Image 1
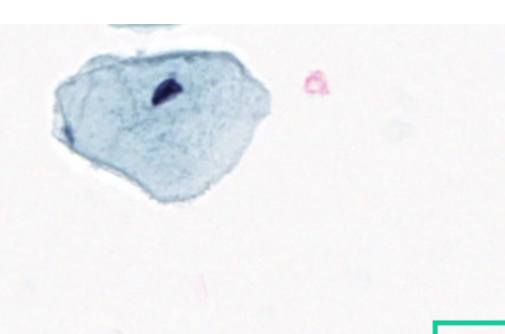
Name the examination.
Pap test, light microscopy.
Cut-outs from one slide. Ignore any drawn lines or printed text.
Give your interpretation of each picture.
Interpretation: intermediate squamous cell(s).
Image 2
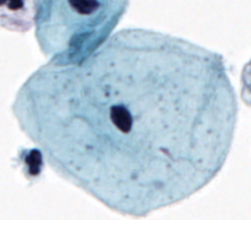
Interpretation: intermediate squamous cell(s).
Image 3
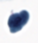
Seen here: squamous metaplasia (category: non-neoplastic finding).
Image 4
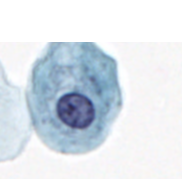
Squamous metaplasia. Category: non-neoplastic finding.
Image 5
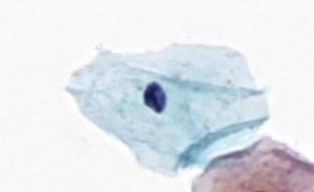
Interpretation: intermediate squamous cell(s).